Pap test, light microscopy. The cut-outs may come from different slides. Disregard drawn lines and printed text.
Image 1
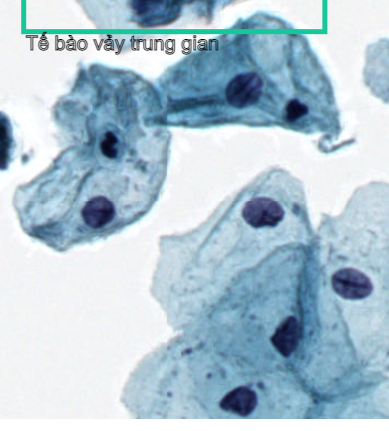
Finding: intermediate squamous cell(s)
Category: normal cellular component
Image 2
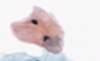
Finding: superficial squamous cell(s)
Category: normal cellular component
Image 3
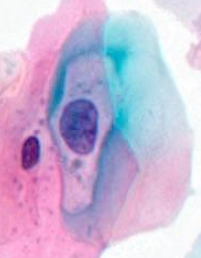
Finding: low-grade squamous intraepithelial lesion (LSIL)
Category: epithelial cell abnormality, squamous
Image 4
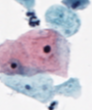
Finding: superficial squamous cell(s)
Category: normal cellular component
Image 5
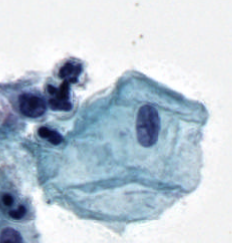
Finding: intermediate squamous cell(s)
Category: normal cellular component
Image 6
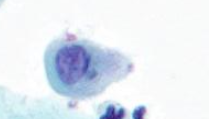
Finding: atypical squamous cells, cannot exclude HSIL (ASC-H)
Category: epithelial cell abnormality, squamous